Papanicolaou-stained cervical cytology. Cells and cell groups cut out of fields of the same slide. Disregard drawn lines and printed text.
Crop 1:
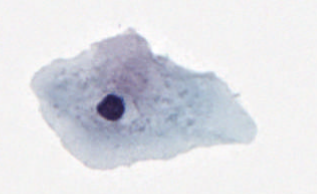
Seen here: intermediate squamous cell(s) (category: normal cellular component).
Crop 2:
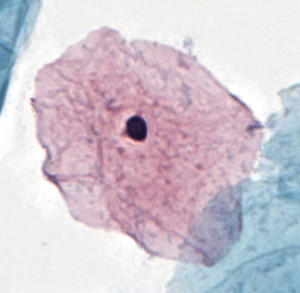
Seen here: superficial squamous cell(s) (category: normal cellular component).
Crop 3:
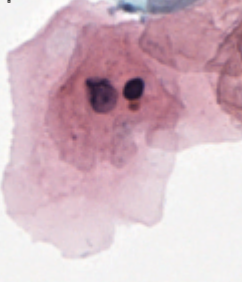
Interpretation: superficial squamous cell(s).
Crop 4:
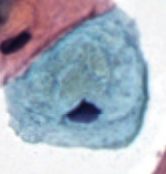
Read as intermediate squamous cell(s).
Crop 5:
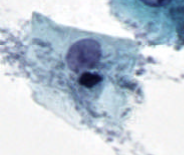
Intermediate squamous cell(s). Category: normal cellular component.
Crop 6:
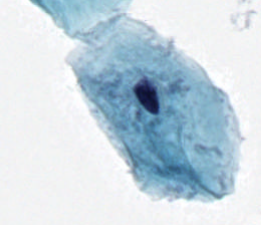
This shows superficial squamous cell(s).